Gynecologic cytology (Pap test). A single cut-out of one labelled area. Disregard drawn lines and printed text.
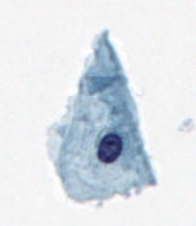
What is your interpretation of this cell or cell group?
Interpretation: intermediate squamous cell(s).